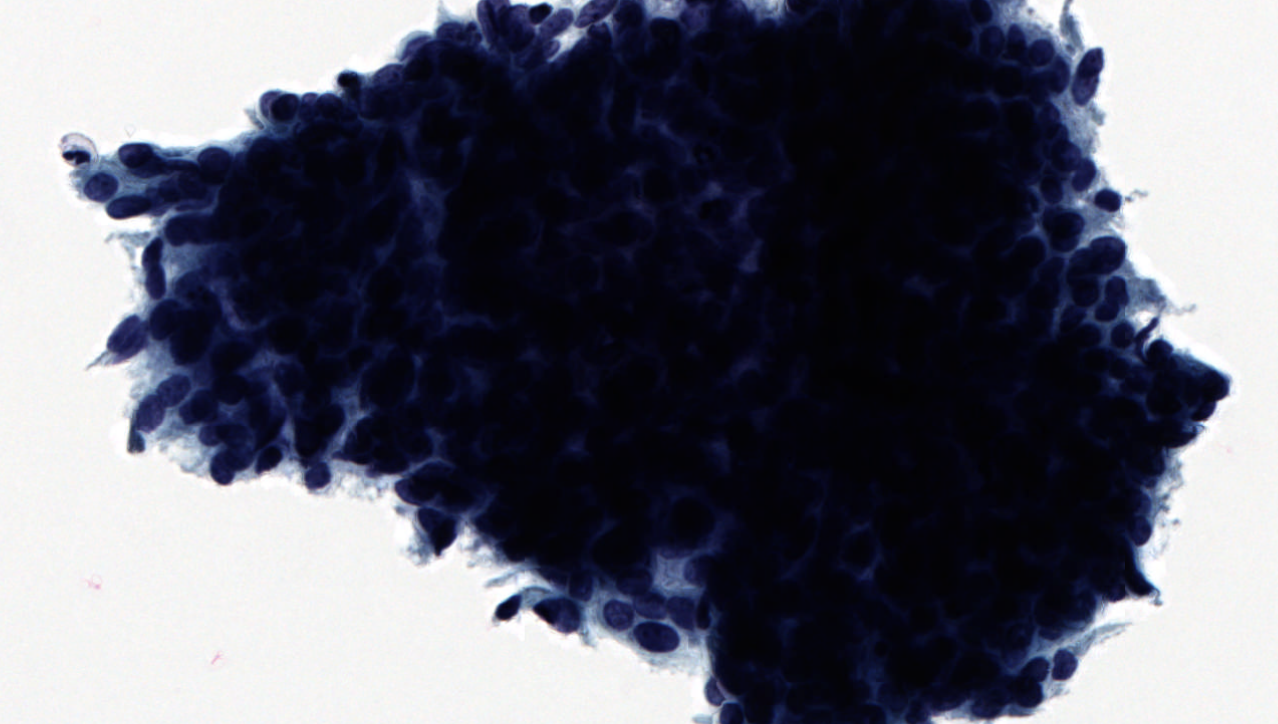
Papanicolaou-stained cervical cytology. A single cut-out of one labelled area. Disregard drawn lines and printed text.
{"finding": "ASC-H", "category": "epithelial cell abnormality, squamous"}